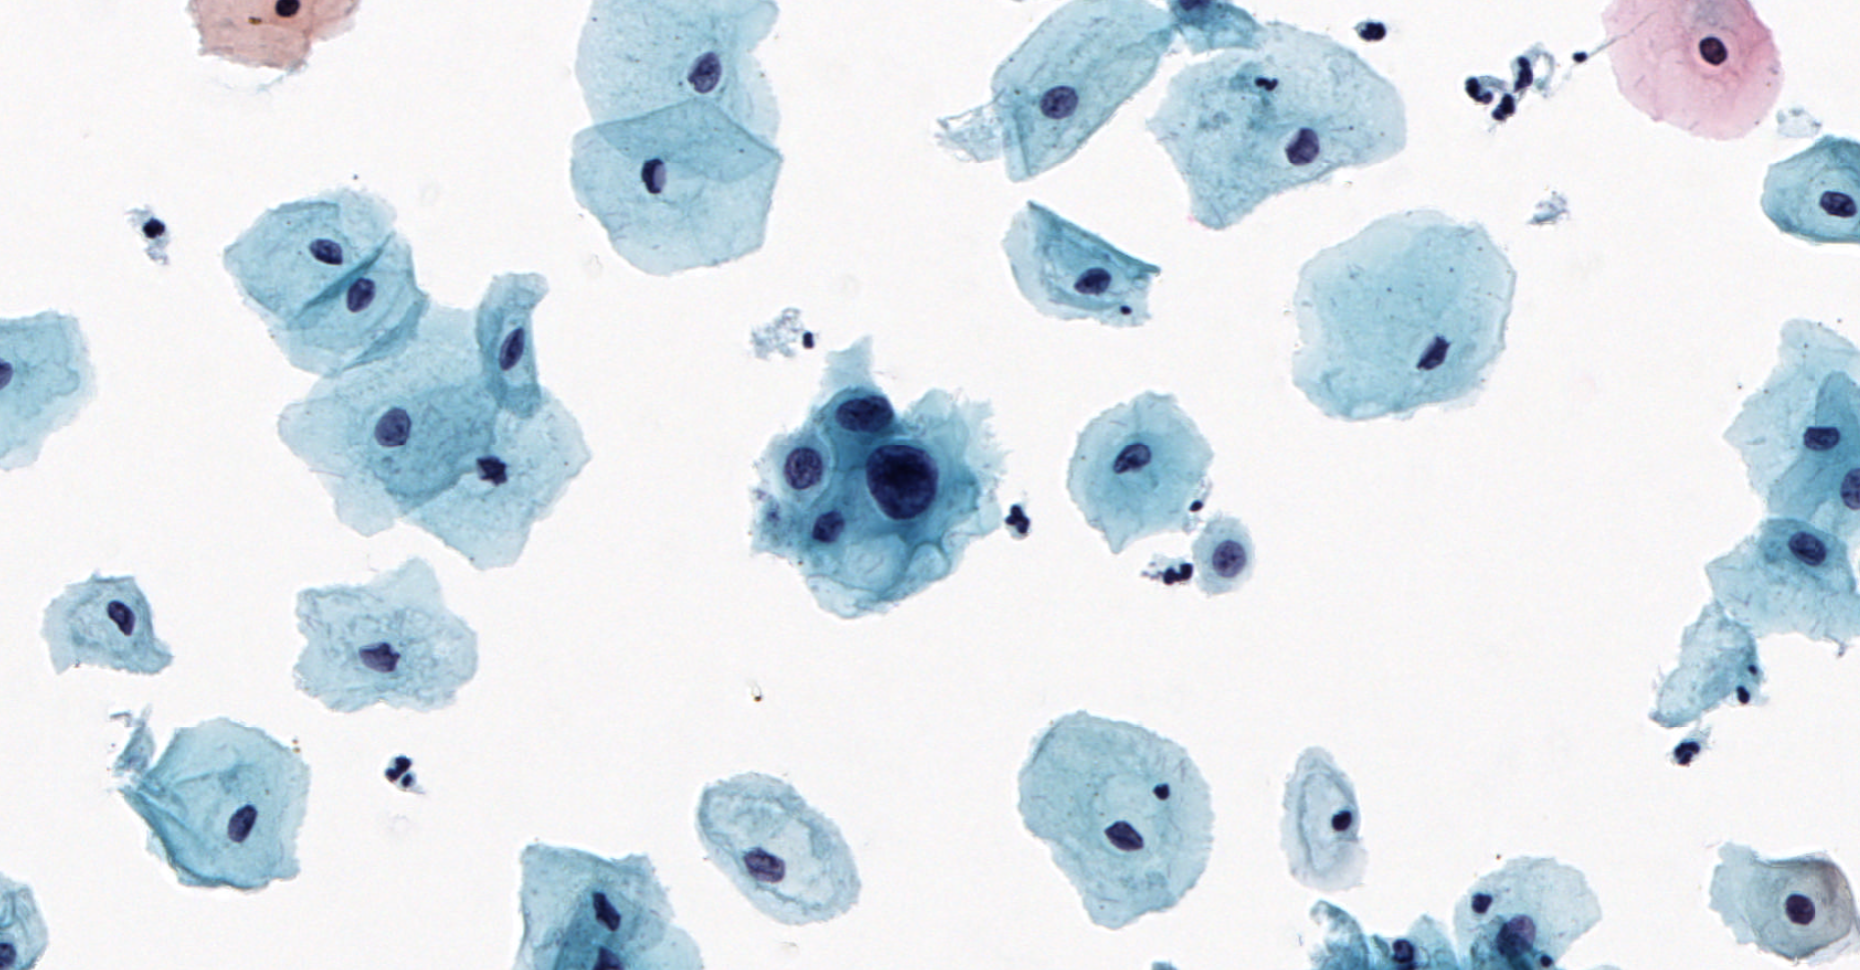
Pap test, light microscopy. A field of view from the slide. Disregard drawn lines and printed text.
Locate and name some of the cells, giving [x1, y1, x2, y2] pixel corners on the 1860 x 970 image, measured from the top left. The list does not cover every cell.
1. LSIL: [651, 316, 1143, 648]